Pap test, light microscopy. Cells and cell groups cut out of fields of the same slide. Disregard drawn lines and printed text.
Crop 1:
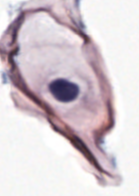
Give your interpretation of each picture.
Superficial squamous cell(s). Category: normal cellular component.
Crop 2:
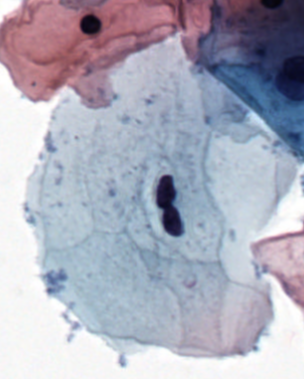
Interpretation: superficial squamous cell(s).
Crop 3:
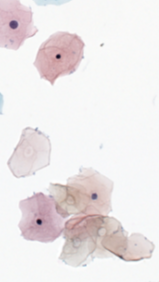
Superficial squamous cell(s). Category: normal cellular component.
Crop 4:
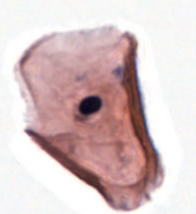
Seen here: superficial squamous cell(s) (category: normal cellular component).
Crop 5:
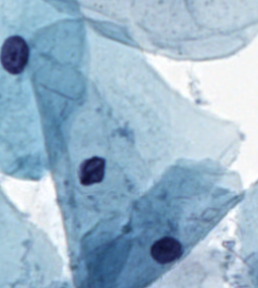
Seen here: intermediate squamous cell(s) (category: normal cellular component).
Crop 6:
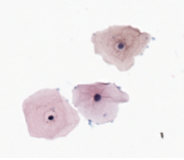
Interpretation: superficial squamous cell(s).
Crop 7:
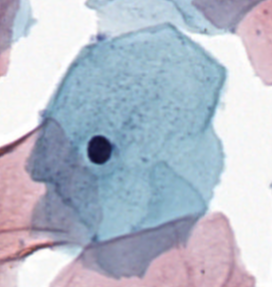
Seen here: superficial squamous cell(s) (category: normal cellular component).
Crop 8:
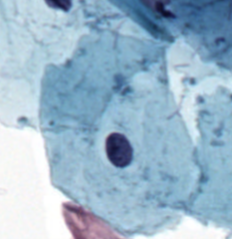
Read as intermediate squamous cell(s).